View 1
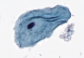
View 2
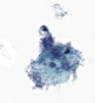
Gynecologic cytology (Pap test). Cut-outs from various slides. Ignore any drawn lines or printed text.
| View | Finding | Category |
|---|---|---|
| 1 | intermediate squamous cell(s) | normal cellular component |
| 2 | shift in flora suggestive of bacterial vaginosis | organism |